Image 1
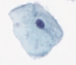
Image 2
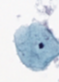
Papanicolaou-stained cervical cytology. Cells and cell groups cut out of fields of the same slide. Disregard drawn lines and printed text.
Image 1: intermediate squamous cell(s)
Image 2: superficial squamous cell(s)